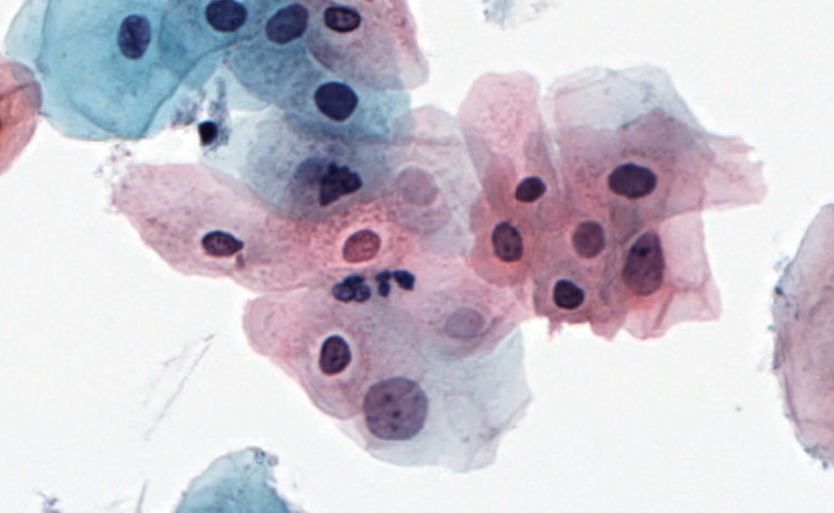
Cervical Pap test under the microscope.
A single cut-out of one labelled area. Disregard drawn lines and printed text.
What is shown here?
Read as low-grade squamous intraepithelial lesion (LSIL).